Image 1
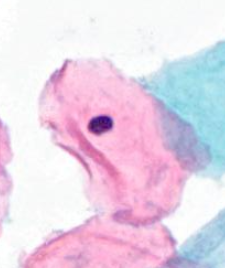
Cervical cytology, Papanicolaou stain.
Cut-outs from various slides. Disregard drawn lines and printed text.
Finding: superficial squamous cell(s)
Category: normal cellular component
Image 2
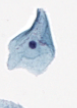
Finding: intermediate squamous cell(s)
Category: normal cellular component
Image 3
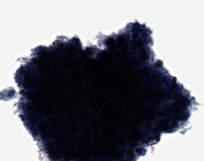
Finding: high-grade squamous intraepithelial lesion (HSIL)
Category: epithelial cell abnormality, squamous
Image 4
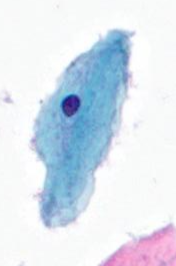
Finding: shift in flora suggestive of bacterial vaginosis
Category: organism
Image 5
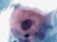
Finding: ASC-US
Category: epithelial cell abnormality, squamous
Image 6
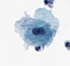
Finding: intermediate squamous cell(s)
Category: normal cellular component